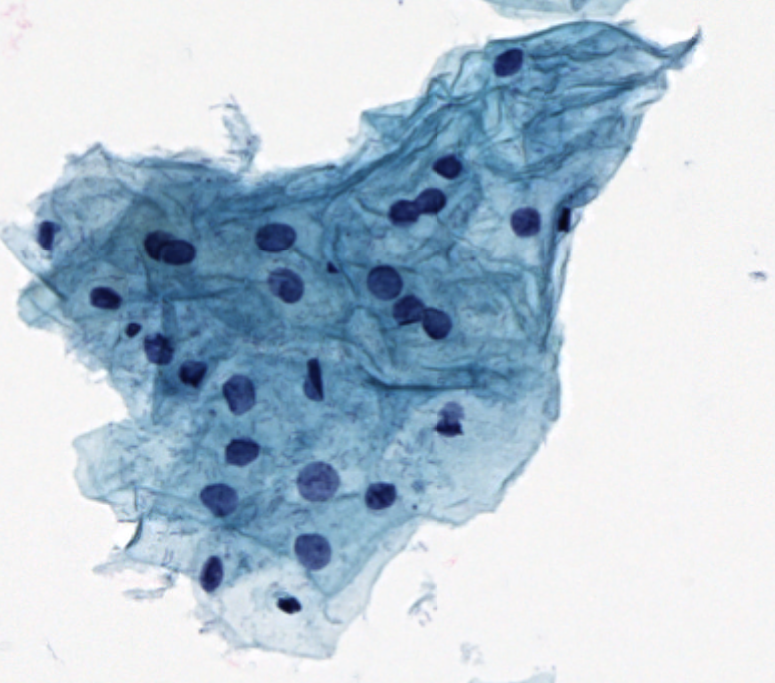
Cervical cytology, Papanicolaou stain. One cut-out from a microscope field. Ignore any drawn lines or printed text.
Squamous cell(s) with repair.